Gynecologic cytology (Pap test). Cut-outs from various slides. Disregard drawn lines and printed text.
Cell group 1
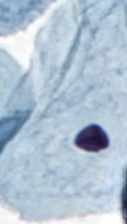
{"finding": "intermediate squamous cell(s)", "category": "normal cellular component"}
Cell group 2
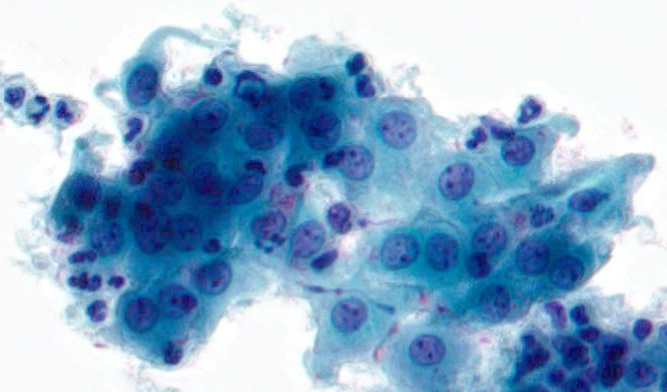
{"finding": "squamous metaplasia", "category": "non-neoplastic finding"}
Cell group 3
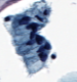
{"finding": "endocervical cell(s)", "category": "normal cellular component"}
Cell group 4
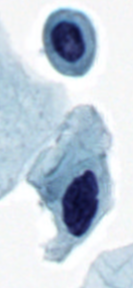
{"finding": "HSIL", "category": "epithelial cell abnormality, squamous"}